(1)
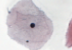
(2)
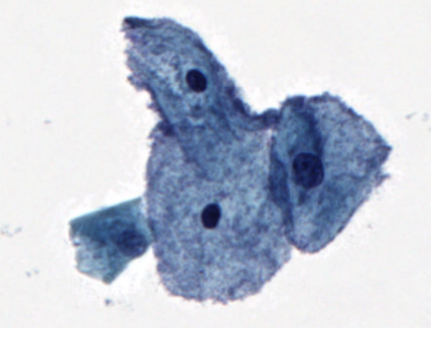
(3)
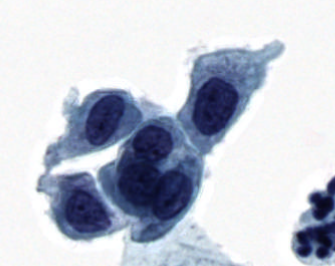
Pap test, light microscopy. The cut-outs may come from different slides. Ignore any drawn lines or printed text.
Image 1: superficial squamous cell(s)
Image 2: shift in flora suggestive of bacterial vaginosis
Image 3: high-grade squamous intraepithelial lesion (HSIL)